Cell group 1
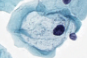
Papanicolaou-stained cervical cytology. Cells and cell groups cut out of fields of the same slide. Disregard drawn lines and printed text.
Finding: LSIL
Category: epithelial cell abnormality, squamous
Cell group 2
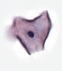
Finding: superficial squamous cell(s)
Category: normal cellular component
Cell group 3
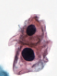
Finding: LSIL
Category: epithelial cell abnormality, squamous
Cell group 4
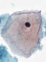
Finding: superficial squamous cell(s)
Category: normal cellular component